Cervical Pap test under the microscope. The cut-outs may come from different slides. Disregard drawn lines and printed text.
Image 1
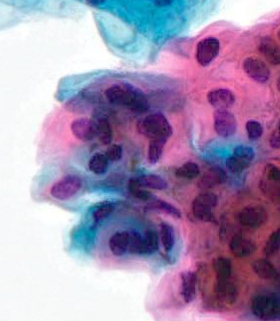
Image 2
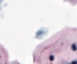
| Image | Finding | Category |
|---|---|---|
| 1 | ASC-US | epithelial cell abnormality, squamous |
| 2 | Trichomonas vaginalis | organism |